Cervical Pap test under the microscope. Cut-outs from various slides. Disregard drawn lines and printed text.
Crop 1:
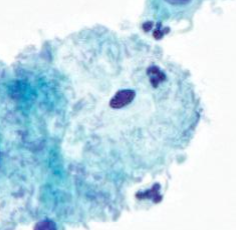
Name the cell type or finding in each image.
Shift in flora suggestive of bacterial vaginosis.
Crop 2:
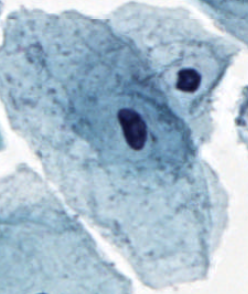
The finding here is intermediate squamous cell(s).
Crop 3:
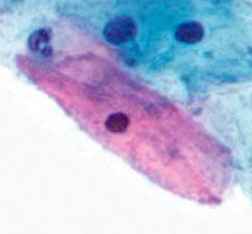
Interpretation: superficial squamous cell(s).
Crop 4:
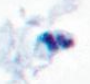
Read as neutrophil(s).
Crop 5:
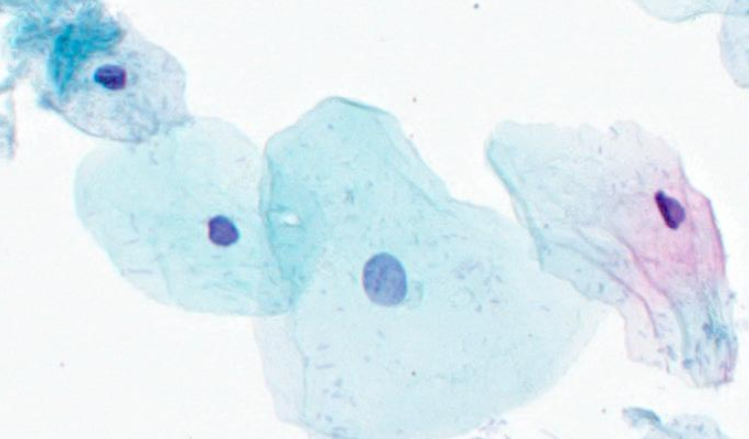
Seen here: intermediate squamous cell(s) (category: normal cellular component).